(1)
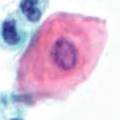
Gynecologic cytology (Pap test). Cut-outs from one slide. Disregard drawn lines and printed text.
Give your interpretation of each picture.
The finding here is intermediate squamous cell(s).
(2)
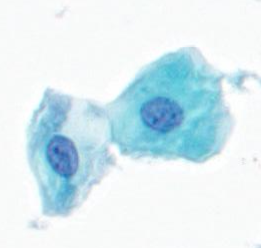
Interpretation: intermediate squamous cell(s).
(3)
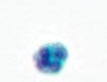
Read as neutrophil(s).
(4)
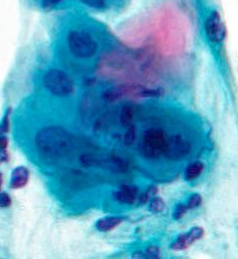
Seen here: squamous metaplasia (category: non-neoplastic finding).
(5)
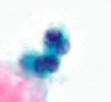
Interpretation: neutrophil(s).
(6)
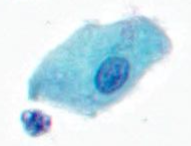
Read as intermediate squamous cell(s).
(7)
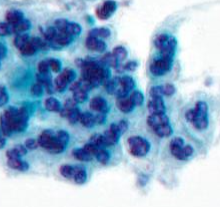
Neutrophil(s).
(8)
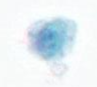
Trichomonas vaginalis.